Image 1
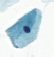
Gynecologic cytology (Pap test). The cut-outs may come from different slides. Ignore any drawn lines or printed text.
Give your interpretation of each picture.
The finding here is intermediate squamous cell(s).
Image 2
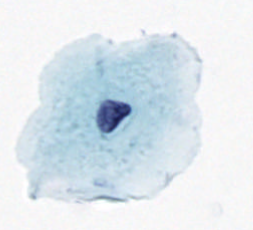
This shows intermediate squamous cell(s).
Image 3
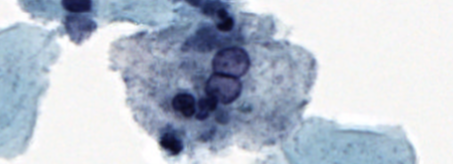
Read as Gardnerella vaginalis (shift in flora suggestive of bacterial vaginosis).